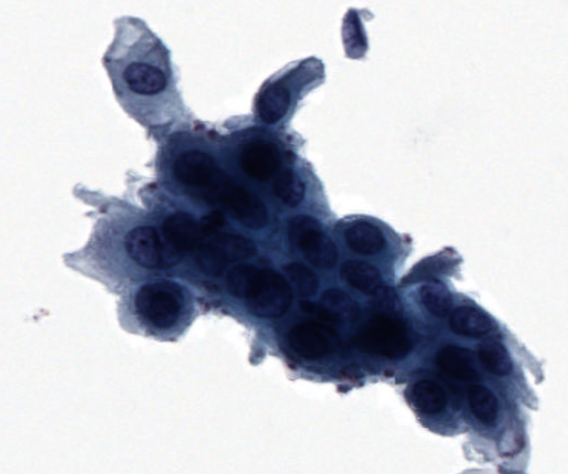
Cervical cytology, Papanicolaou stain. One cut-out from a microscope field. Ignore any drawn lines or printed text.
Atypical endocervical cells, not otherwise specified. Category: epithelial cell abnormality, glandular.